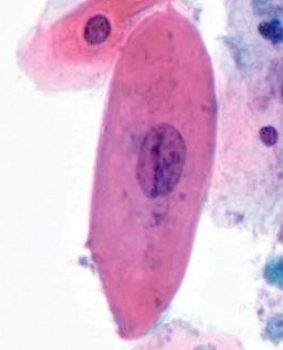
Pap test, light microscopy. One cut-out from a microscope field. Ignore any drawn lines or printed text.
ASC-US.